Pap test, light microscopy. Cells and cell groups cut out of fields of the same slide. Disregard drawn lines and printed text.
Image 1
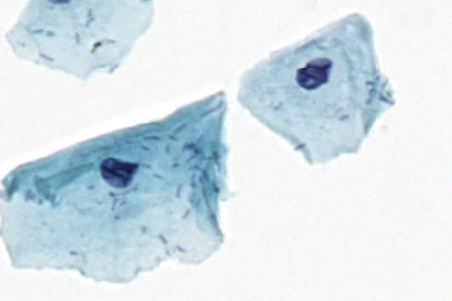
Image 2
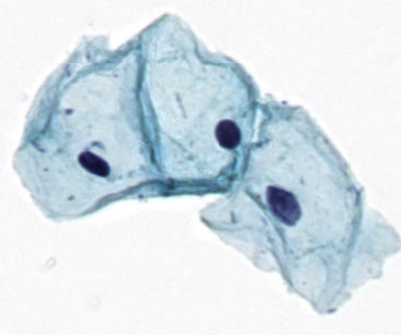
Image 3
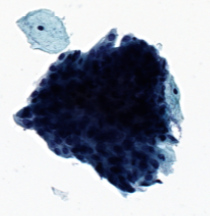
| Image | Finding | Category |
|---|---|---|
| 1 | intermediate squamous cell(s) | normal cellular component |
| 2 | superficial squamous cell(s) | normal cellular component |
| 3 | endocervical glandular cell(s) | normal cellular component |